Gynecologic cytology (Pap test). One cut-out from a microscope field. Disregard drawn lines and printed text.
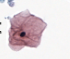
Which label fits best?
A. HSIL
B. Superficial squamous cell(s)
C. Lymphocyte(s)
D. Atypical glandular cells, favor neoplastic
B. Superficial squamous cell(s)